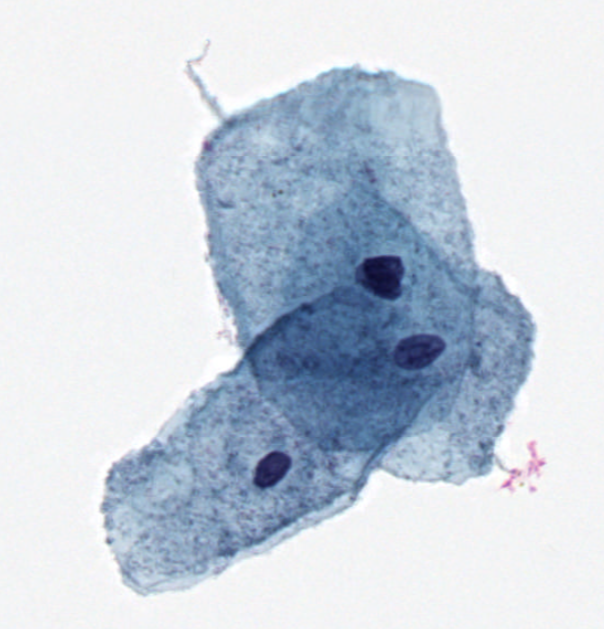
Papanicolaou-stained cervical cytology.
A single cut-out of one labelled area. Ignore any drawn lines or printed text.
{"finding": "intermediate squamous cell(s)", "category": "normal cellular component"}